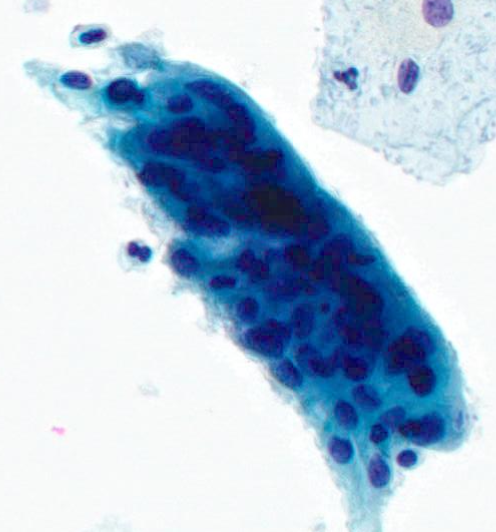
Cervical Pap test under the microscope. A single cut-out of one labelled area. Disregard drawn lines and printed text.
{"finding": "adenocarcinoma in situ", "category": "epithelial cell abnormality, glandular"}